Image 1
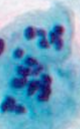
Papanicolaou-stained cervical cytology.
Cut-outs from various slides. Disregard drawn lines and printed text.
Polymorphonuclear neutrophil(s).
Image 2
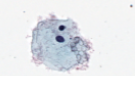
Interpretation: superficial squamous cell(s).
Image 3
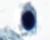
The finding here is atypical endocervical cells, NOS.
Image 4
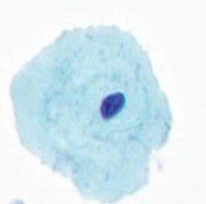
The finding here is intermediate squamous cell(s).
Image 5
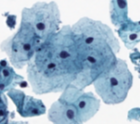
The finding here is intermediate squamous cell(s).